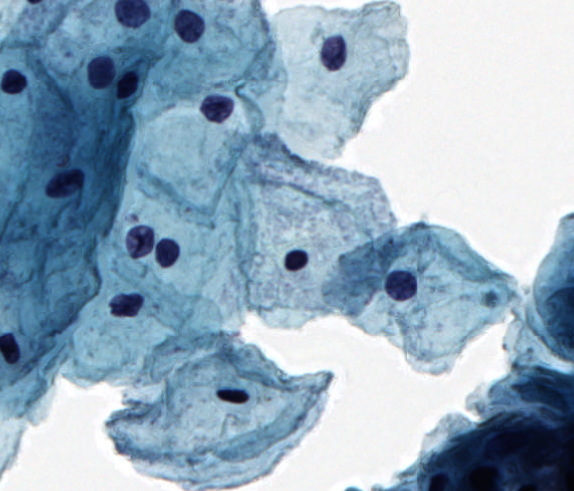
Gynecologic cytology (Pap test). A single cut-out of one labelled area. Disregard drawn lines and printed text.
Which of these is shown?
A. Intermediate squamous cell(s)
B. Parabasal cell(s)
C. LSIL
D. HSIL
A. Intermediate squamous cell(s)